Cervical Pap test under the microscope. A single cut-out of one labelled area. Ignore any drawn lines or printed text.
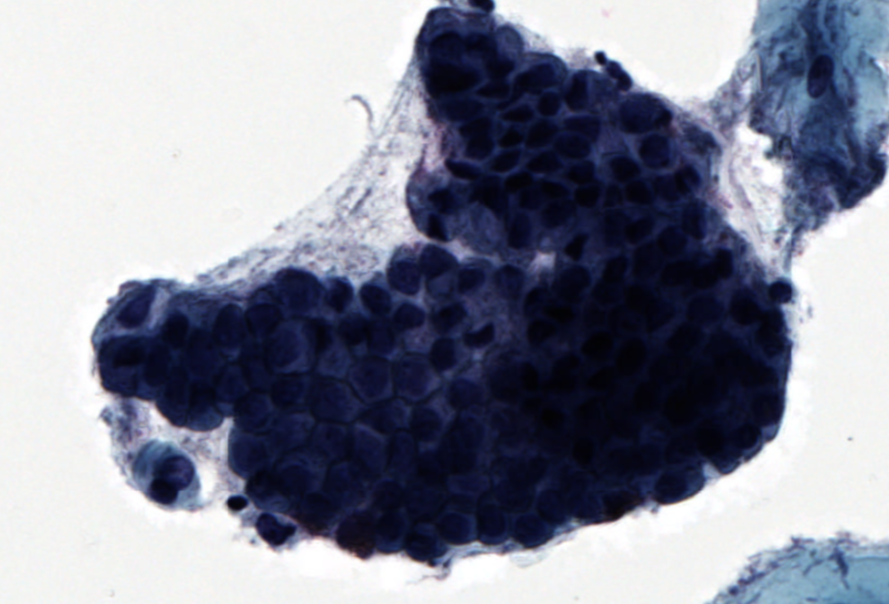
{"finding": "endocervical cell(s)", "category": "normal cellular component"}